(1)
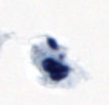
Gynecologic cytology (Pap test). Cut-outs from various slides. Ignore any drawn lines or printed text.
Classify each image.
Read as polymorphonuclear neutrophil(s).
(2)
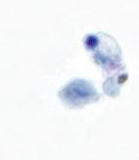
Read as Trichomonas vaginalis.
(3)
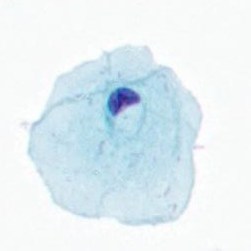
Read as intermediate squamous cell(s).
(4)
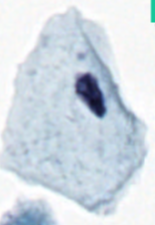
The finding here is superficial squamous cell(s).
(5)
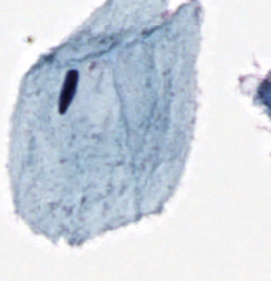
Read as intermediate squamous cell(s).
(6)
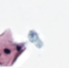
The finding here is Trichomonas vaginalis.